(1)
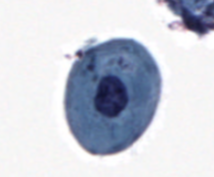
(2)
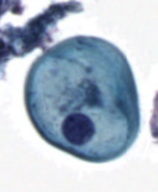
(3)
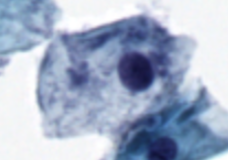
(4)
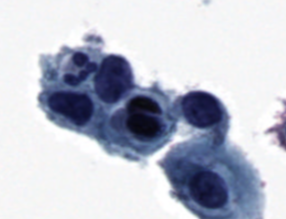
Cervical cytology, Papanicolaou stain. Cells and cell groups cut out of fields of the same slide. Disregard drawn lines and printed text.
Image 1: squamous metaplasia
Image 2: atypical squamous cells of undetermined significance (ASC-US)
Image 3: intermediate squamous cell(s)
Image 4: atypical squamous cells, cannot exclude HSIL (ASC-H)